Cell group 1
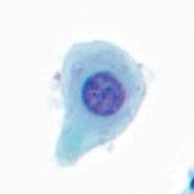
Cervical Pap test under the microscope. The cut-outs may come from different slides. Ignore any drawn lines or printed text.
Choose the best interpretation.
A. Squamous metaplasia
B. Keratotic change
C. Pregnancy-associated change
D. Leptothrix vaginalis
A. Squamous metaplasia
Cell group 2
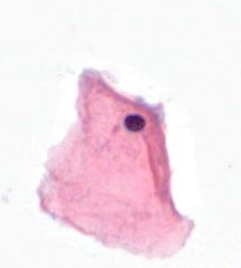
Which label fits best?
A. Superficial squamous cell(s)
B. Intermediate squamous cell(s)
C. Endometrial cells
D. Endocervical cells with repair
A. Superficial squamous cell(s)
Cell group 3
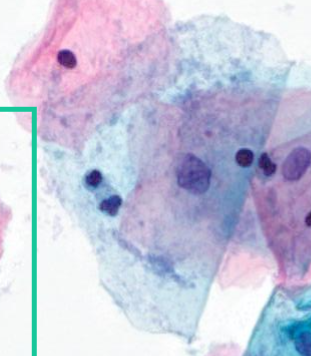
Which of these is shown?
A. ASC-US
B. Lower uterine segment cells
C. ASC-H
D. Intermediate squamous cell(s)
D. Intermediate squamous cell(s)